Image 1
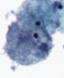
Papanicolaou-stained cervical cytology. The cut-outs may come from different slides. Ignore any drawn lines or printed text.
Gardnerella vaginalis.
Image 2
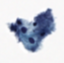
This shows Gardnerella vaginalis.
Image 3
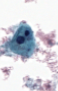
This shows squamous metaplasia.
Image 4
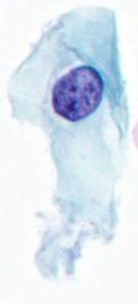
Low-grade squamous intraepithelial lesion (LSIL).
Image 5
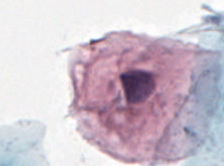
Superficial squamous cell(s).
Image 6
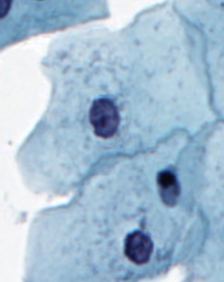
Intermediate squamous cell(s).